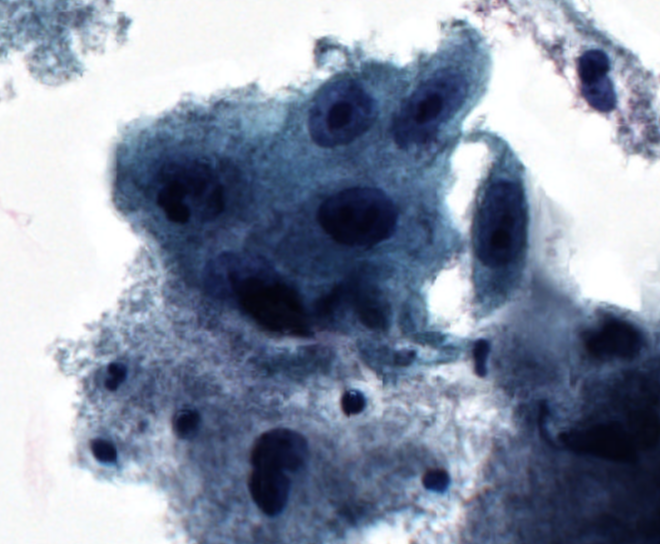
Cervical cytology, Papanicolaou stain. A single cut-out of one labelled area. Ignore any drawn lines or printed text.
Read as atypical glandular cells, NOS.